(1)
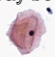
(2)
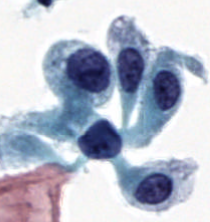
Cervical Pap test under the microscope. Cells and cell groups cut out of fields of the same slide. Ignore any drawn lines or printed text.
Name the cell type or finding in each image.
Image 1: superficial squamous cell(s)
Image 2: HSIL